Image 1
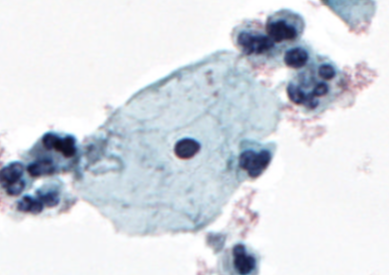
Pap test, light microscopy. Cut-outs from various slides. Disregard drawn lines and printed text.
Finding: superficial squamous cell(s)
Category: normal cellular component
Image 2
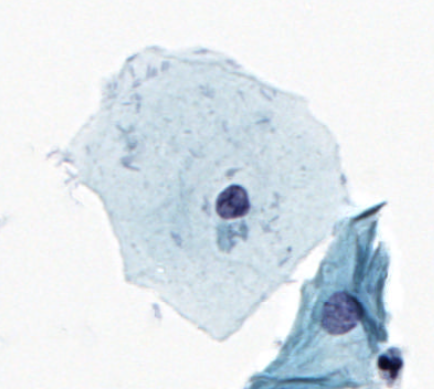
Finding: intermediate squamous cell(s)
Category: normal cellular component
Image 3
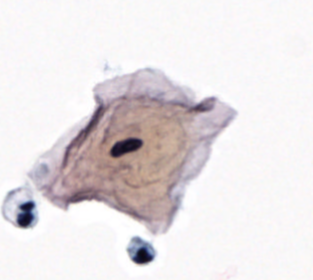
Finding: superficial squamous cell(s)
Category: normal cellular component
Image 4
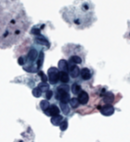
Finding: endometrial cells
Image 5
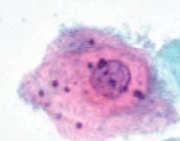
Finding: atypical squamous cells of undetermined significance (ASC-US)
Category: epithelial cell abnormality, squamous